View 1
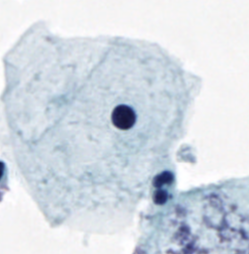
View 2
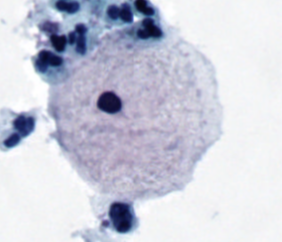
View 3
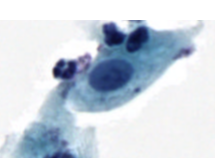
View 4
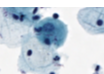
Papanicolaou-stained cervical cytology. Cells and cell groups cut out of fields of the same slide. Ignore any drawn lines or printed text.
{"view_1": "superficial squamous cell(s)", "view_2": "superficial squamous cell(s)", "view_3": "squamous metaplasia", "view_4": "squamous metaplasia"}